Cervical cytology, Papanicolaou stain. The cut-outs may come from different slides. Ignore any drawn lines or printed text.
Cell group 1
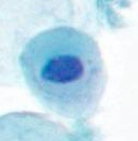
Squamous metaplasia.
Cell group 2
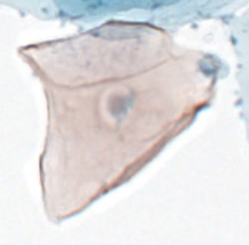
The finding here is superficial squamous cell(s).
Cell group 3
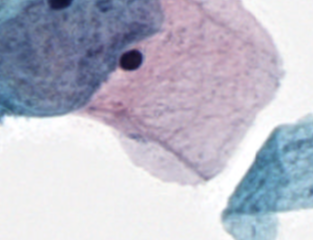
This shows superficial squamous cell(s).